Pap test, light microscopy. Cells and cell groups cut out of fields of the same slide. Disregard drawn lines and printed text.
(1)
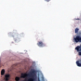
Read as Trichomonas vaginalis.
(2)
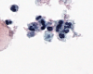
This shows Trichomonas vaginalis.
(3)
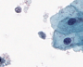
Interpretation: Trichomonas vaginalis.
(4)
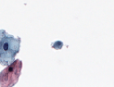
Interpretation: Trichomonas vaginalis.